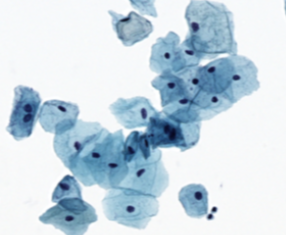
Cervical Pap test under the microscope.
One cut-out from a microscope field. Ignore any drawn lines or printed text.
Finding: intermediate squamous cell(s)
Category: normal cellular component